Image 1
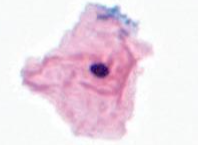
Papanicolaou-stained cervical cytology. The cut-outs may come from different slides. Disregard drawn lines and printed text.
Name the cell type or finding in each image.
This shows superficial squamous cell(s).
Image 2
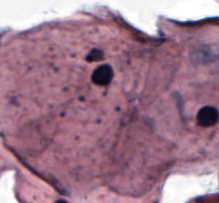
Superficial squamous cell(s). Category: normal cellular component.
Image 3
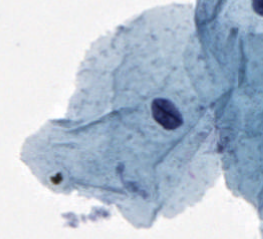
Seen here: intermediate squamous cell(s) (category: normal cellular component).
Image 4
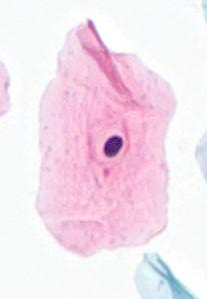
The finding here is superficial squamous cell(s).
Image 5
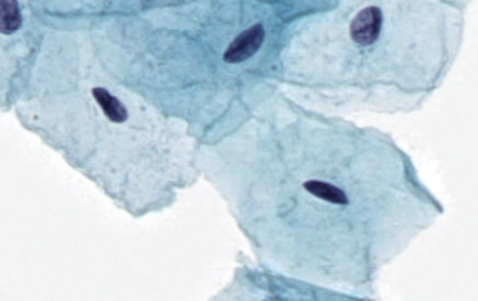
Superficial squamous cell(s). Category: normal cellular component.